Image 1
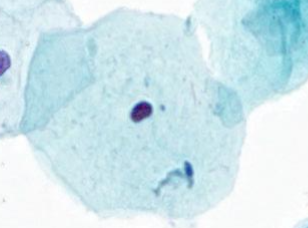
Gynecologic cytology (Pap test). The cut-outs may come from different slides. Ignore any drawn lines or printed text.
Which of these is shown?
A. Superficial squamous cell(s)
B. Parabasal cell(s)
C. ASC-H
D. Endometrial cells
A. Superficial squamous cell(s)
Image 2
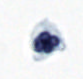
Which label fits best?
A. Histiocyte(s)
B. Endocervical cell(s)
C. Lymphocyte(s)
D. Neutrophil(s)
D. Neutrophil(s)